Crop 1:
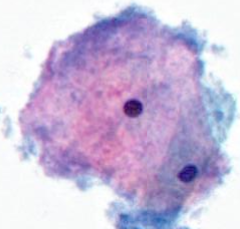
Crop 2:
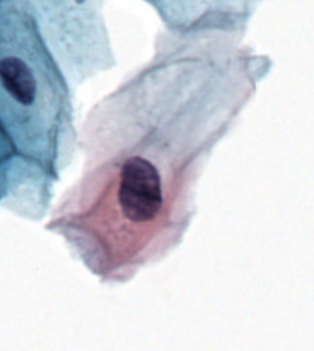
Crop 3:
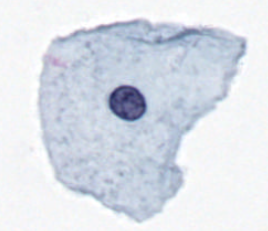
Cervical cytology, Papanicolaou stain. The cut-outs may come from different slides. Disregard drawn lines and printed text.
Crop 1: Gardnerella vaginalis
Crop 2: ASC-US
Crop 3: intermediate squamous cell(s)